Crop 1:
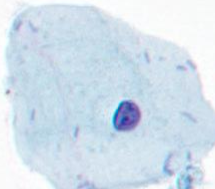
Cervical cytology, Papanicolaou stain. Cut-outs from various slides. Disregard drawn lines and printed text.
Finding: intermediate squamous cell(s)
Category: normal cellular component
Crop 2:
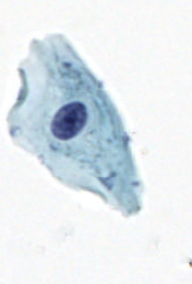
Finding: intermediate squamous cell(s)
Category: normal cellular component
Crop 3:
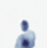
Finding: Trichomonas vaginalis
Category: organism